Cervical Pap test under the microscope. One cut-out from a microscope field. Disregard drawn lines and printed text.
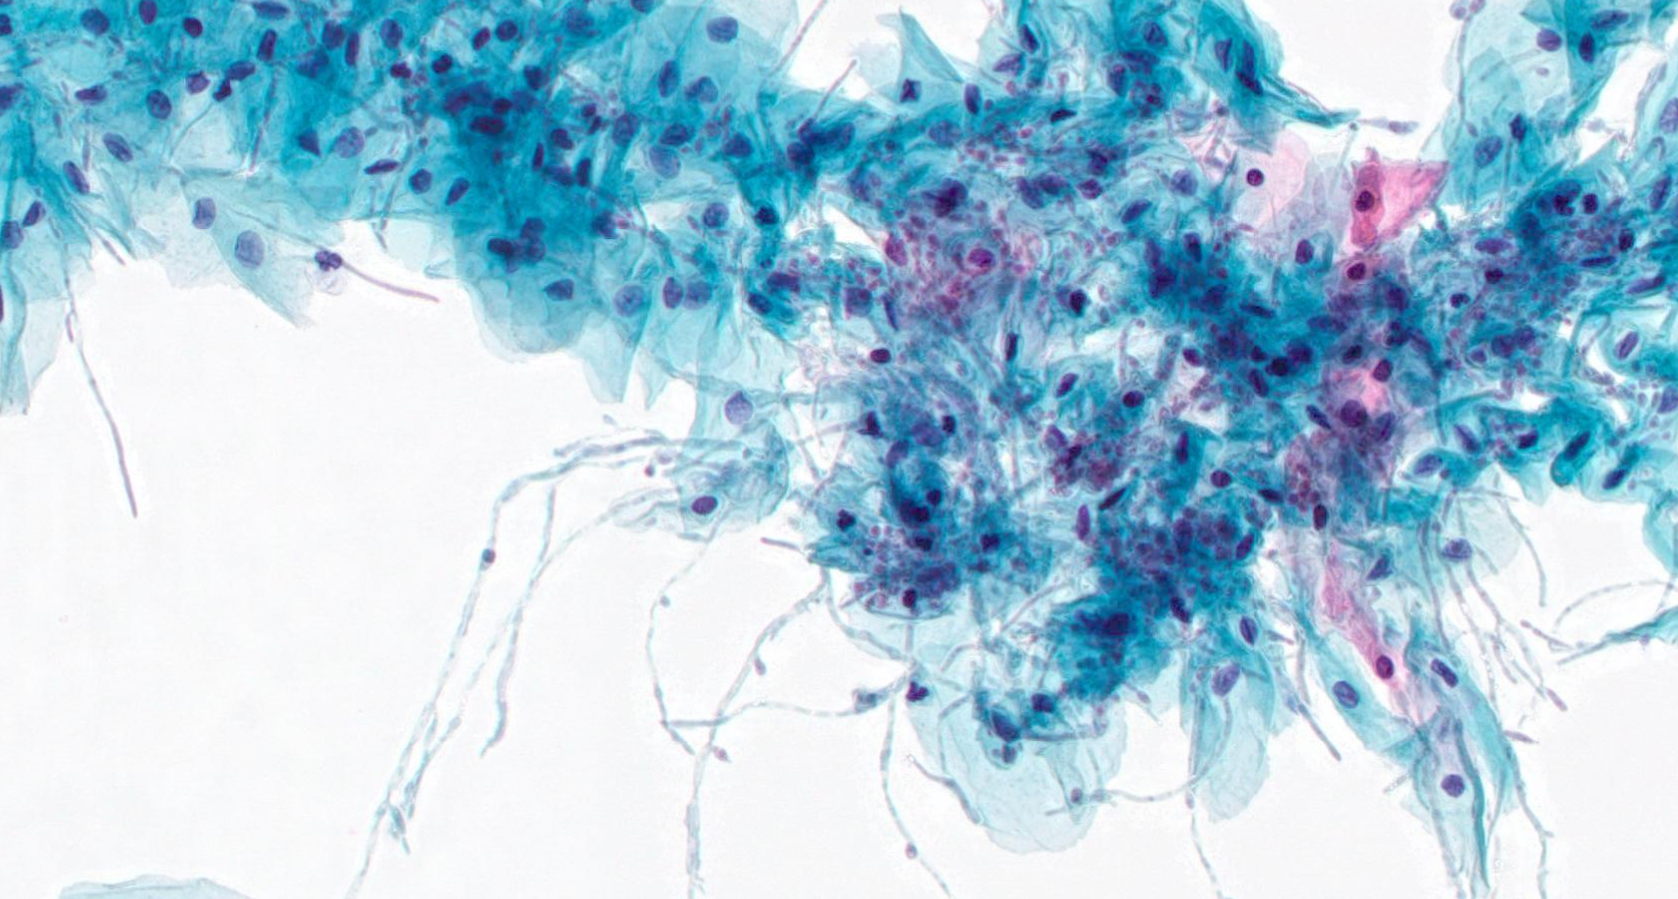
Read as Candida spp.